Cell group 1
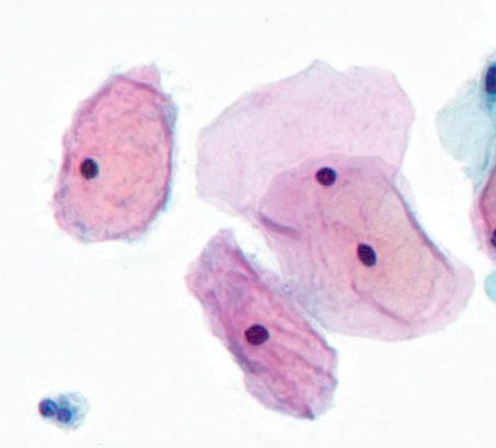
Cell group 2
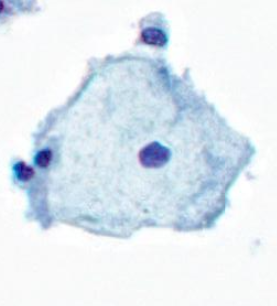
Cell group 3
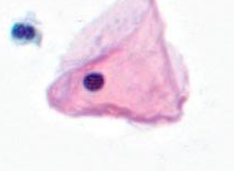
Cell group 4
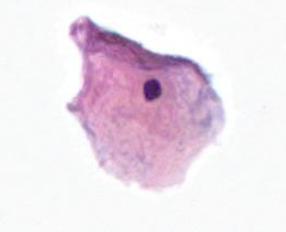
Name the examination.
Pap test, light microscopy.
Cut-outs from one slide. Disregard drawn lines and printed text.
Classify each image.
Cell group 1: superficial squamous cell(s)
Cell group 2: intermediate squamous cell(s)
Cell group 3: superficial squamous cell(s)
Cell group 4: superficial squamous cell(s)